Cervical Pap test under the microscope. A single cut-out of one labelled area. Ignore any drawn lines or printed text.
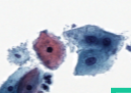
{"finding": "Gardnerella vaginalis", "category": "organism"}